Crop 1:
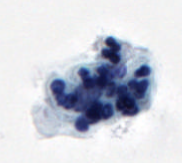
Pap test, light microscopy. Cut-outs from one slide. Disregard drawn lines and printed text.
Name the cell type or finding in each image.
Neutrophil(s).
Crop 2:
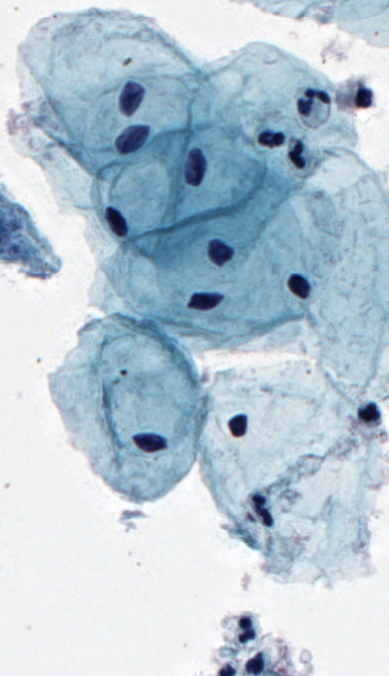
Interpretation: intermediate squamous cell(s).
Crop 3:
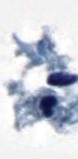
Neutrophil(s).
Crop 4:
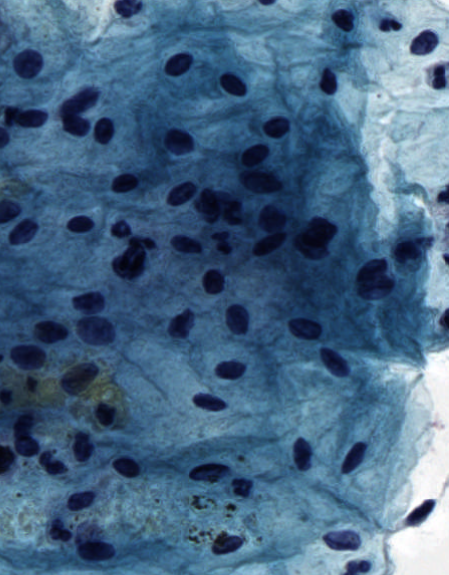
Interpretation: intermediate squamous cell(s).
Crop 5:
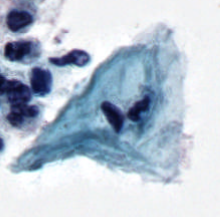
This shows intermediate squamous cell(s).
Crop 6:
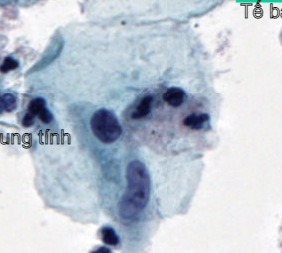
The finding here is intermediate squamous cell(s).
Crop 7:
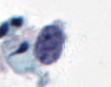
The finding here is histiocyte(s).
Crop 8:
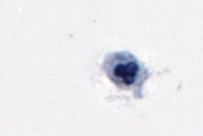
This shows neutrophil(s).